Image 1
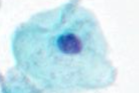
Cervical cytology, Papanicolaou stain.
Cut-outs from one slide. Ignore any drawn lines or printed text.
This shows intermediate squamous cell(s).
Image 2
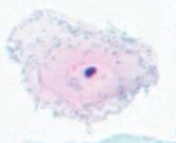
This shows superficial squamous cell(s).
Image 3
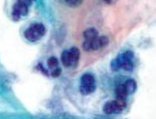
Polymorphonuclear neutrophil(s).
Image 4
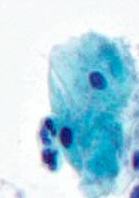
Seen here: superficial squamous cell(s) (category: normal cellular component).
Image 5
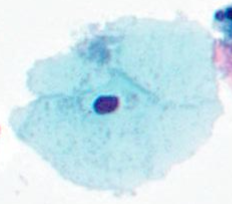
Read as superficial squamous cell(s).